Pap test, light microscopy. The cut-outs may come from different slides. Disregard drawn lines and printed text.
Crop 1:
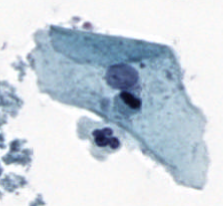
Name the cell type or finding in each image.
Seen here: intermediate squamous cell(s) (category: normal cellular component).
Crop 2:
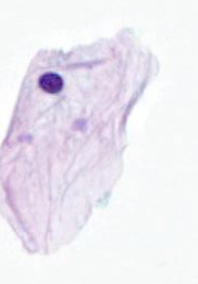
Interpretation: superficial squamous cell(s).
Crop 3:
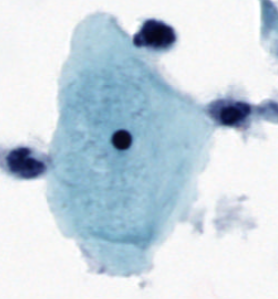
This shows superficial squamous cell(s).
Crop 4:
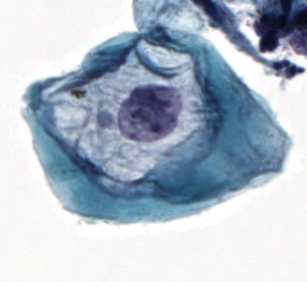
This shows LSIL.
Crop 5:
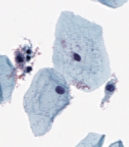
The finding here is intermediate squamous cell(s).
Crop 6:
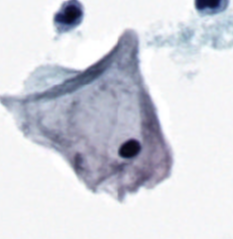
Interpretation: superficial squamous cell(s).